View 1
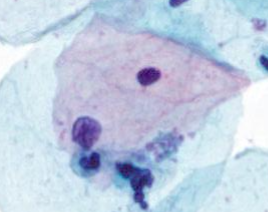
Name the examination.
Gynecologic cytology (Pap test).
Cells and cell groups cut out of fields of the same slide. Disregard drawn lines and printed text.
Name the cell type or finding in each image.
Interpretation: superficial squamous cell(s).
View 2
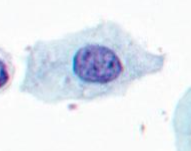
Interpretation: atypical squamous cells of undetermined significance (ASC-US).
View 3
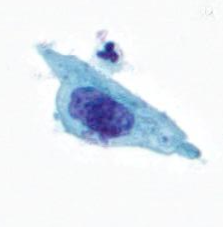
Interpretation: HSIL.
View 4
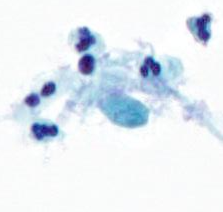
Read as neutrophil(s).